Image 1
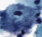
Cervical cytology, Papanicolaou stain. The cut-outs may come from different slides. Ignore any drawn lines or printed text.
The finding here is Gardnerella vaginalis.
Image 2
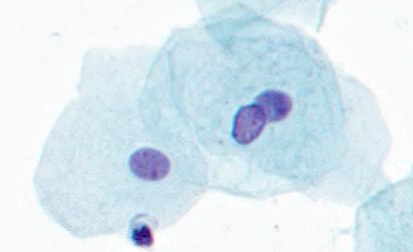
Interpretation: intermediate squamous cell(s).
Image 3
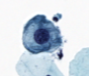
Seen here: low-grade squamous intraepithelial lesion (LSIL) (category: epithelial cell abnormality, squamous).
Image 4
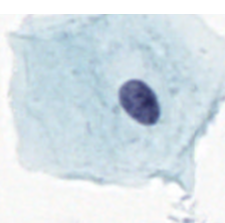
Interpretation: intermediate squamous cell(s).
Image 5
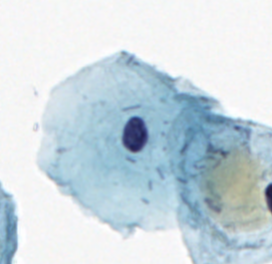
Seen here: intermediate squamous cell(s) (category: normal cellular component).
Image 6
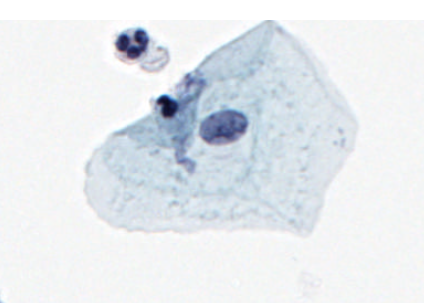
Read as intermediate squamous cell(s).